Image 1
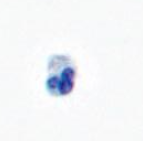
Papanicolaou-stained cervical cytology.
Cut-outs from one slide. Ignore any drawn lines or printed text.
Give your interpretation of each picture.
Read as polymorphonuclear neutrophil(s).
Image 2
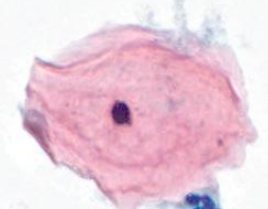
Interpretation: superficial squamous cell(s).
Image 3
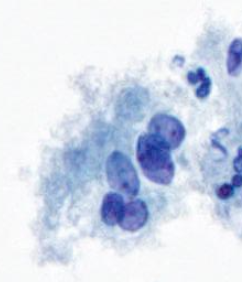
The finding here is endocervical glandular cell(s).
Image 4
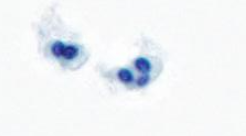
The finding here is polymorphonuclear neutrophil(s).
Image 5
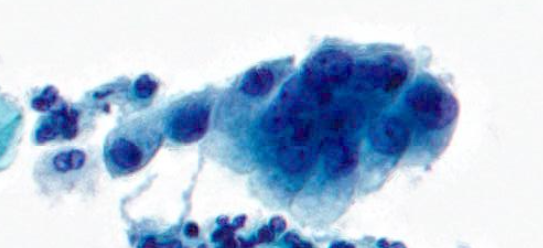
Endocervical glandular cell(s). Category: normal cellular component.